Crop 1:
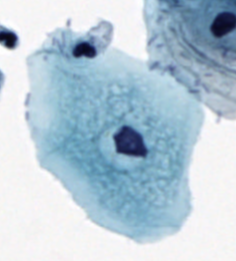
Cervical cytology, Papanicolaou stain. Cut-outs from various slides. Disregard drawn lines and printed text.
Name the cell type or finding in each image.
Intermediate squamous cell(s).
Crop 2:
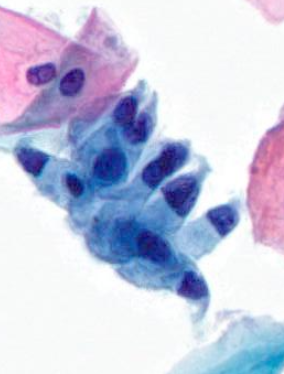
The finding here is endocervical cell(s).
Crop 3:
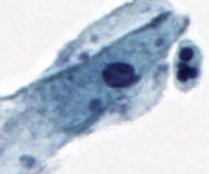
This shows intermediate squamous cell(s).
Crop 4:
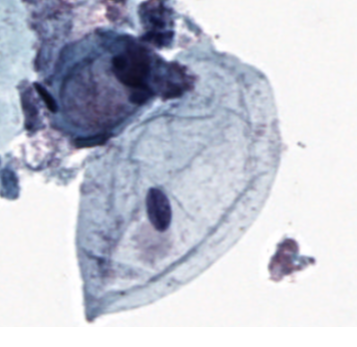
Read as intermediate squamous cell(s).
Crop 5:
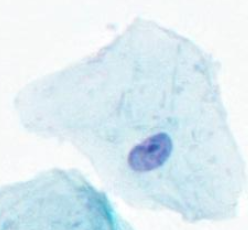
Intermediate squamous cell(s).
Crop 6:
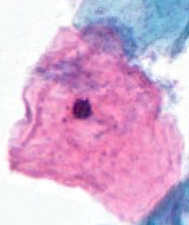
This shows superficial squamous cell(s).
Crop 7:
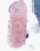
The finding here is squamous cell(s) with a perinuclear halo.
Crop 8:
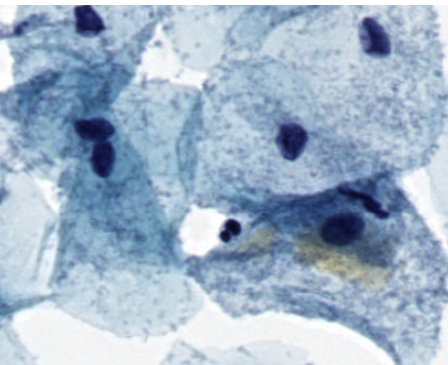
The finding here is superficial squamous cell(s).